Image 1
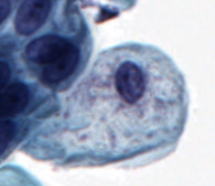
Gynecologic cytology (Pap test).
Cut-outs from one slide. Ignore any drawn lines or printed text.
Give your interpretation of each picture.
The finding here is intermediate squamous cell(s).
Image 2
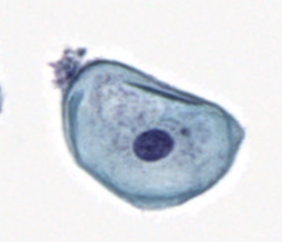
The finding here is atypical squamous cells of undetermined significance (ASC-US).
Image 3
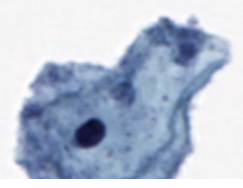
Interpretation: intermediate squamous cell(s).